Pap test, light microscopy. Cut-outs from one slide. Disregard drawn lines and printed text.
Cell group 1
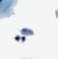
Seen here: Trichomonas vaginalis (category: organism).
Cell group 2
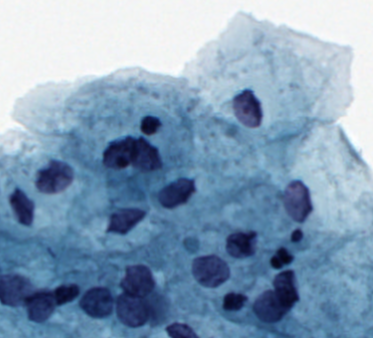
Squamous cell(s) with repair.
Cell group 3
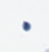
This shows Trichomonas vaginalis.
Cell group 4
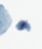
Interpretation: Trichomonas vaginalis.
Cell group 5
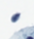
The finding here is Trichomonas vaginalis.